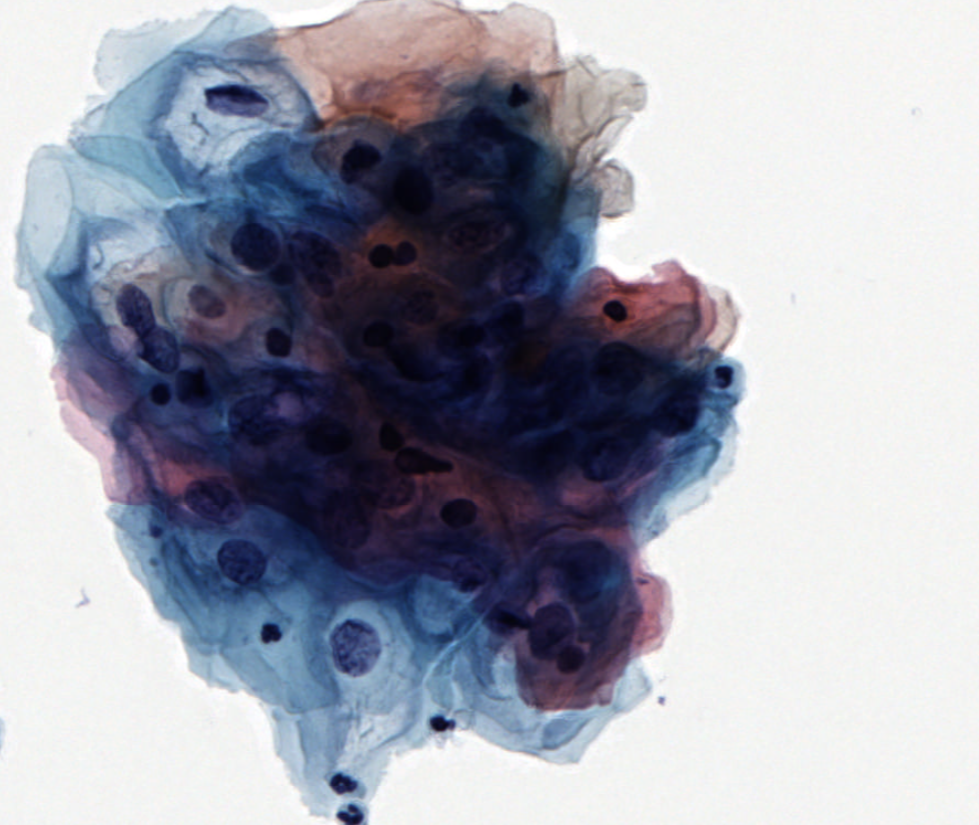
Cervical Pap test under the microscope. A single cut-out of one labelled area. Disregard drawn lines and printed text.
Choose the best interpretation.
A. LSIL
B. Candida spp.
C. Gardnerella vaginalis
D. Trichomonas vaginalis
A. LSIL